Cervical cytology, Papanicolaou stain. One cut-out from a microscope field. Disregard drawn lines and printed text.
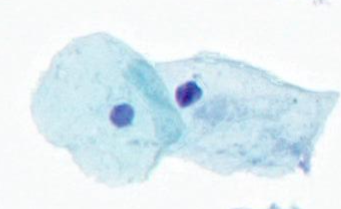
Finding: intermediate squamous cell(s)
Category: normal cellular component